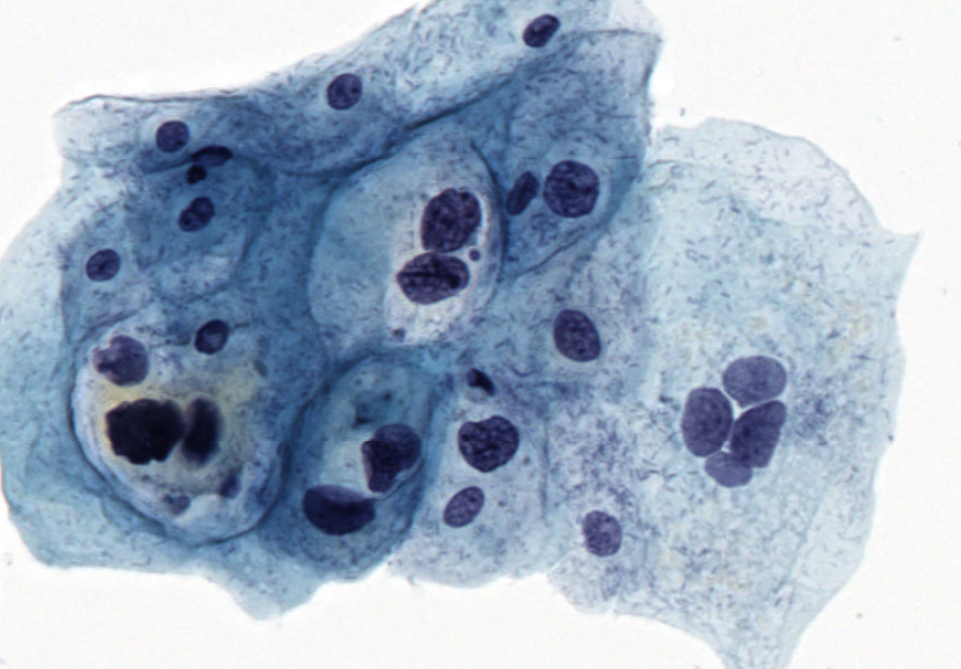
Papanicolaou-stained cervical cytology.
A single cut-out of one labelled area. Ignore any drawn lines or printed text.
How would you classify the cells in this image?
This shows low-grade squamous intraepithelial lesion (LSIL).